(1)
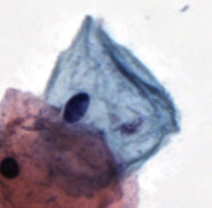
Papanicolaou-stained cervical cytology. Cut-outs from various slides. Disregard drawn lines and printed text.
{"finding": "intermediate squamous cell(s)", "category": "normal cellular component"}
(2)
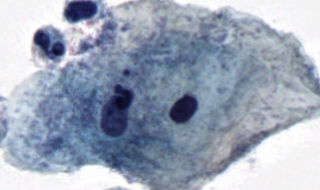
{"finding": "intermediate squamous cell(s)", "category": "normal cellular component"}
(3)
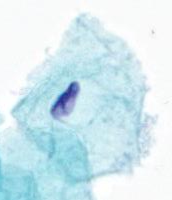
{"finding": "intermediate squamous cell(s)", "category": "normal cellular component"}